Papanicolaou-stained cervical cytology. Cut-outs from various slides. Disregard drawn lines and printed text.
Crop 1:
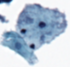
Finding: Gardnerella vaginalis (shift in flora suggestive of bacterial vaginosis)
Category: organism
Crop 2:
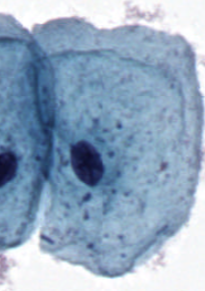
Finding: intermediate squamous cell(s)
Category: normal cellular component
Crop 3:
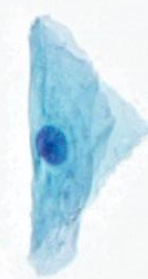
Finding: intermediate squamous cell(s)
Category: normal cellular component